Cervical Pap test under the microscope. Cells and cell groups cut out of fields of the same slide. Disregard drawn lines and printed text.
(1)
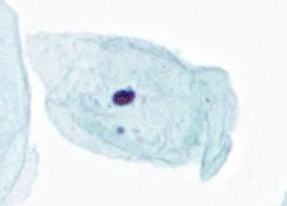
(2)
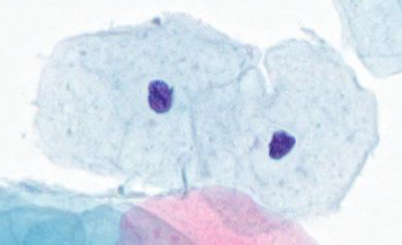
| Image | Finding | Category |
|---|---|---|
| 1 | superficial squamous cell(s) | normal cellular component |
| 2 | intermediate squamous cell(s) | normal cellular component |